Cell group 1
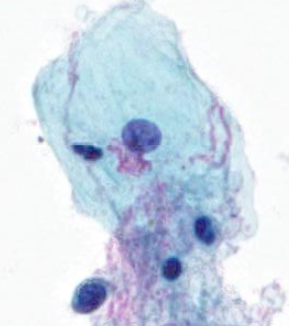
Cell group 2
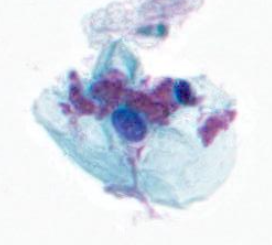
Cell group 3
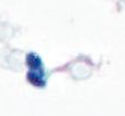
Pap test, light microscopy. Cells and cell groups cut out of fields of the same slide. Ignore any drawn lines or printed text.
Cell group 1: intermediate squamous cell(s)
Cell group 2: intermediate squamous cell(s)
Cell group 3: polymorphonuclear neutrophil(s)